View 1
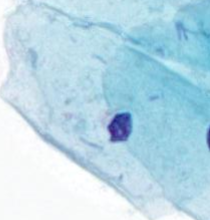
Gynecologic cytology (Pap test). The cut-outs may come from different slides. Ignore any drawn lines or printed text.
Read as intermediate squamous cell(s).
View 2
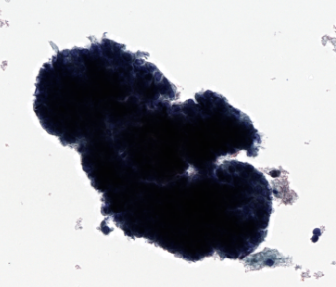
Read as HSIL.
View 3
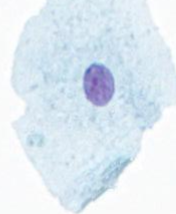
Read as intermediate squamous cell(s).
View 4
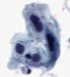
Interpretation: low-grade squamous intraepithelial lesion (LSIL).
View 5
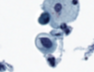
The finding here is atypical squamous cells of undetermined significance (ASC-US).
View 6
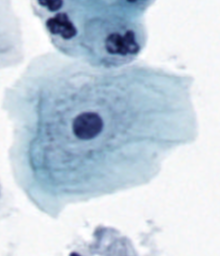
The finding here is intermediate squamous cell(s).